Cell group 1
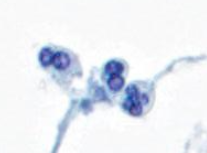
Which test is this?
Cervical Pap test under the microscope.
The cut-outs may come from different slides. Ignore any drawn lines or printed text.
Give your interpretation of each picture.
Read as polymorphonuclear neutrophil(s).
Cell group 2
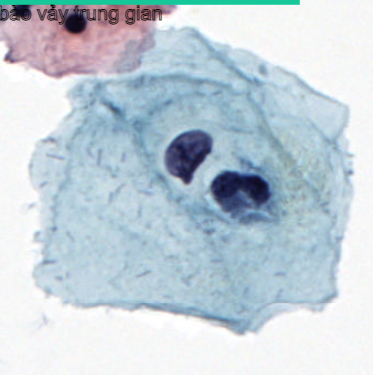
Intermediate squamous cell(s). Category: normal cellular component.
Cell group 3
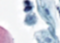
The finding here is Trichomonas vaginalis.
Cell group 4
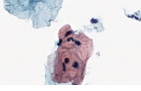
Superficial squamous cell(s).